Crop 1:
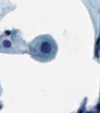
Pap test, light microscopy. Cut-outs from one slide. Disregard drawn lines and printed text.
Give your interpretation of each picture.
Squamous metaplasia.
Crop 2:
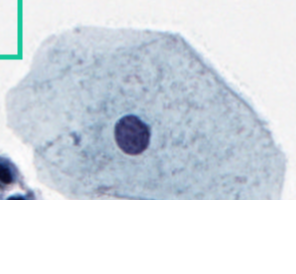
The finding here is intermediate squamous cell(s).
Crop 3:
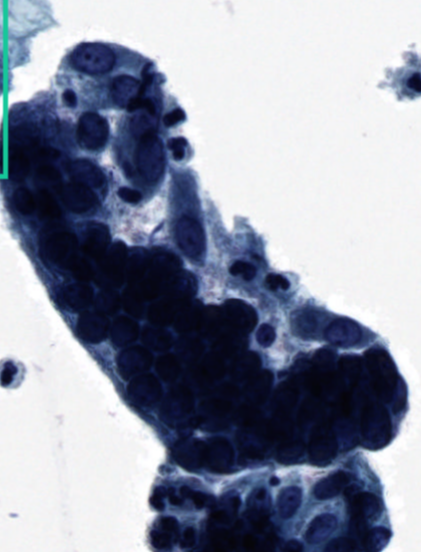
Seen here: endocervical cell(s) (category: normal cellular component).
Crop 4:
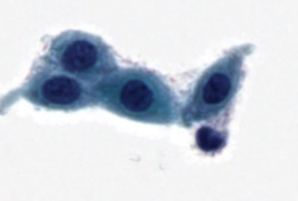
Interpretation: squamous metaplasia.
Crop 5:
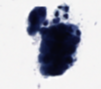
The finding here is endometrial cells.
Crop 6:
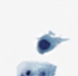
Squamous metaplasia. Category: non-neoplastic finding.